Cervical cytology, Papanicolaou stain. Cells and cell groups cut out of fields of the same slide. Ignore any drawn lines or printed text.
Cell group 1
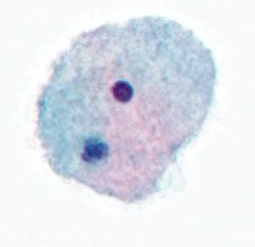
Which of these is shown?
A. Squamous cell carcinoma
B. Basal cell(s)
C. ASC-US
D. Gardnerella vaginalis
D. Gardnerella vaginalis
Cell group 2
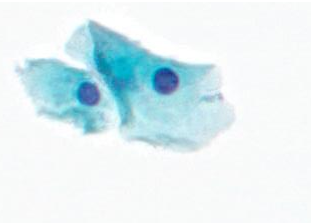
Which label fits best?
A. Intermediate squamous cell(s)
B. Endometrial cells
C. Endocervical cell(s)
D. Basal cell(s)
A. Intermediate squamous cell(s)